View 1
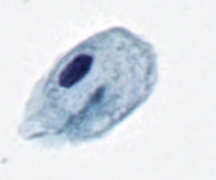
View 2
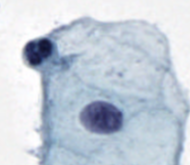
Papanicolaou-stained cervical cytology.
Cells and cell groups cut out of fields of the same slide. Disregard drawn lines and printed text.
{"view_1": "superficial squamous cell(s)", "view_2": "intermediate squamous cell(s)"}